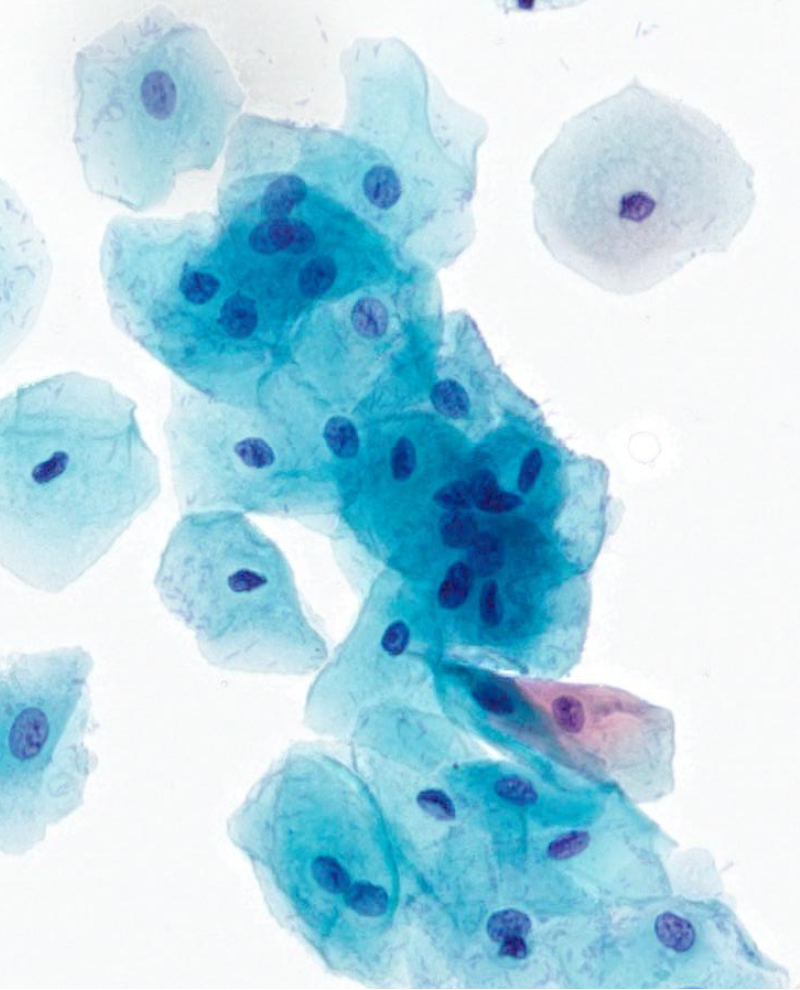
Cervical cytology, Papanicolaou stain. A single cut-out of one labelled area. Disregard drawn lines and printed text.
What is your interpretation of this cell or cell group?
The finding here is intermediate squamous cell(s).